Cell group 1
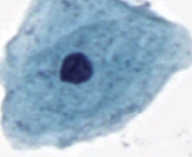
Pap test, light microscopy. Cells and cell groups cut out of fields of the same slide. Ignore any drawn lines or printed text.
Intermediate squamous cell(s).
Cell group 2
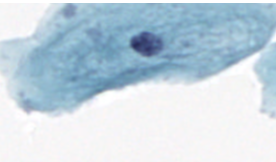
This shows intermediate squamous cell(s).
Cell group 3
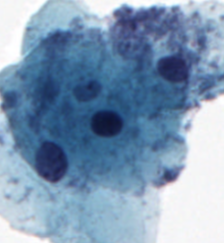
Shift in flora suggestive of bacterial vaginosis.
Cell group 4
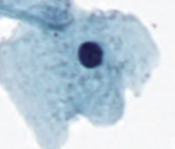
Superficial squamous cell(s). Category: normal cellular component.
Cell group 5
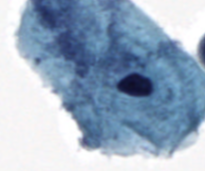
Seen here: superficial squamous cell(s) (category: normal cellular component).